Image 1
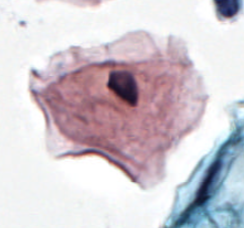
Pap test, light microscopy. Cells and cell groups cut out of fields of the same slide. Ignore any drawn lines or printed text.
Seen here: superficial squamous cell(s) (category: normal cellular component).
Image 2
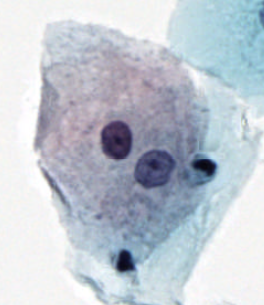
The finding here is intermediate squamous cell(s).
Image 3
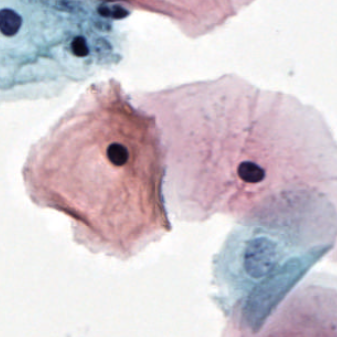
Seen here: superficial squamous cell(s) (category: normal cellular component).
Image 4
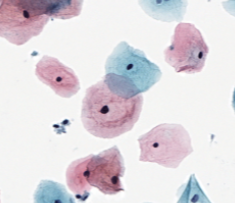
The finding here is superficial squamous cell(s).
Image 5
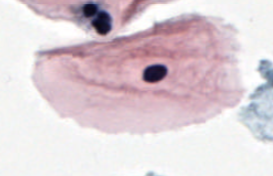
Superficial squamous cell(s).